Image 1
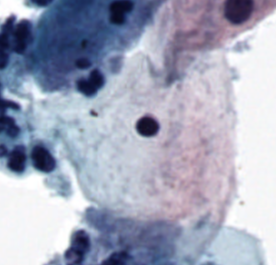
Cervical Pap test under the microscope.
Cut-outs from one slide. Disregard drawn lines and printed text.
Seen here: superficial squamous cell(s) (category: normal cellular component).
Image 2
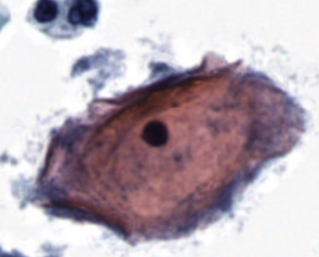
Read as Gardnerella vaginalis (shift in flora suggestive of bacterial vaginosis).
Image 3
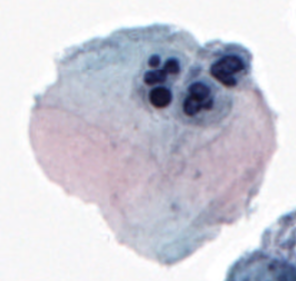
This shows superficial squamous cell(s).
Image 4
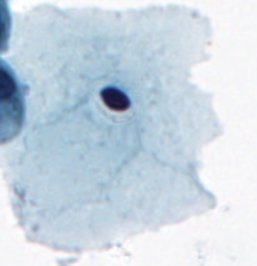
Interpretation: superficial squamous cell(s).
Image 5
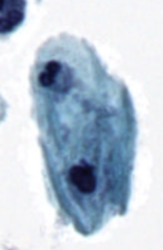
Superficial squamous cell(s).
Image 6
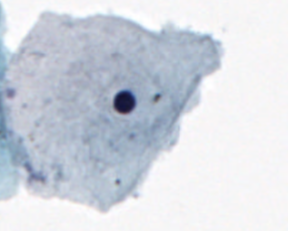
Interpretation: superficial squamous cell(s).